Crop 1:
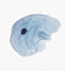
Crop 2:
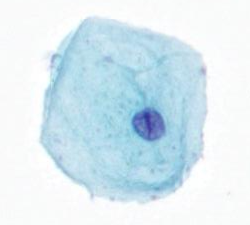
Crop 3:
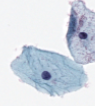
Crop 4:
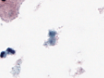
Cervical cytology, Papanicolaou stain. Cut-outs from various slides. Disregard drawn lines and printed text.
Crop 1: intermediate squamous cell(s)
Crop 2: intermediate squamous cell(s)
Crop 3: intermediate squamous cell(s)
Crop 4: Trichomonas vaginalis